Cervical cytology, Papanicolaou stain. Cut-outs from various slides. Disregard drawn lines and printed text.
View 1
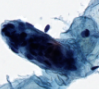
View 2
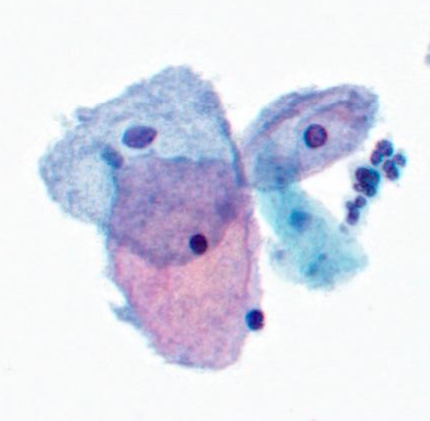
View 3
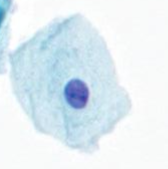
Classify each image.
View 1: squamous metaplasia
View 2: Gardnerella vaginalis (shift in flora suggestive of bacterial vaginosis)
View 3: intermediate squamous cell(s)